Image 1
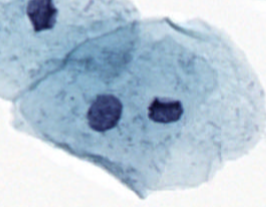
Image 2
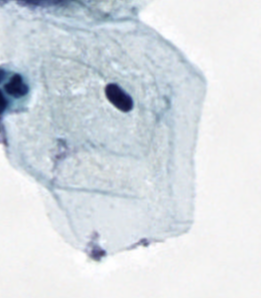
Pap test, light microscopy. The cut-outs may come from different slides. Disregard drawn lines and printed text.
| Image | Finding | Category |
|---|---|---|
| 1 | intermediate squamous cell(s) | normal cellular component |
| 2 | intermediate squamous cell(s) | normal cellular component |